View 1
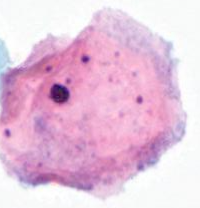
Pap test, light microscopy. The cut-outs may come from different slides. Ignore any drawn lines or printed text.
Superficial squamous cell(s). Category: normal cellular component.
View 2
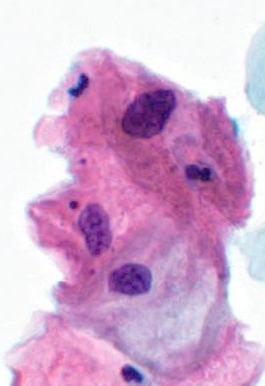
This shows atypical squamous cells of undetermined significance (ASC-US).